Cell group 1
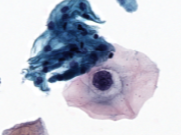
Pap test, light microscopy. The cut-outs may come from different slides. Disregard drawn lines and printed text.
The finding here is LSIL.
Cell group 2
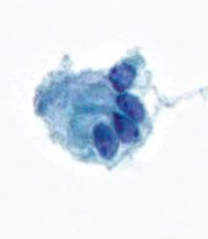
Seen here: endocervical glandular cell(s) (category: normal cellular component).
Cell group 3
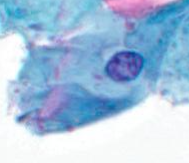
This shows intermediate squamous cell(s).
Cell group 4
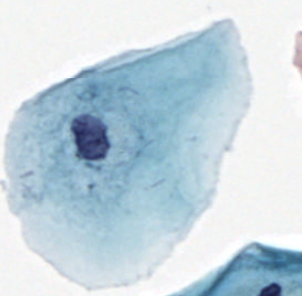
This shows intermediate squamous cell(s).
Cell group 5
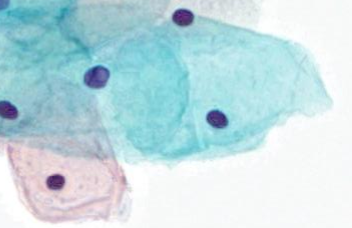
The finding here is superficial squamous cell(s).